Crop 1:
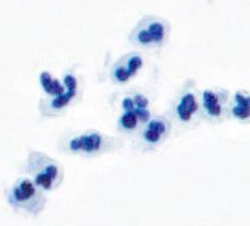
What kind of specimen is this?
Pap test, light microscopy.
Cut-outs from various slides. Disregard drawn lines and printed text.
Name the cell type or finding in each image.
This shows polymorphonuclear neutrophil(s).
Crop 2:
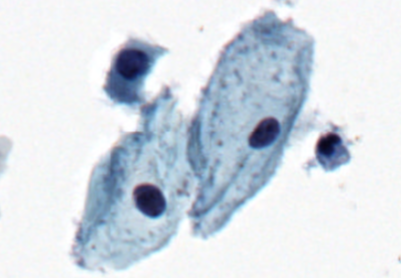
Intermediate squamous cell(s).
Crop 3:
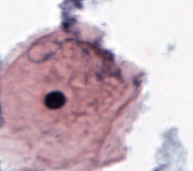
The finding here is superficial squamous cell(s).